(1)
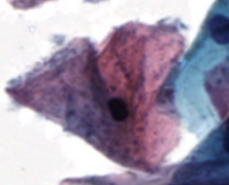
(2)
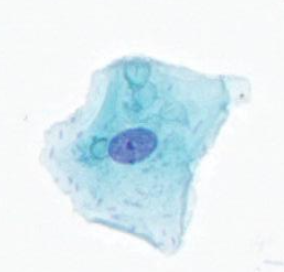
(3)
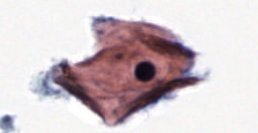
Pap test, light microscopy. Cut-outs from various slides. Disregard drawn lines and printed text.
Image 1: superficial squamous cell(s)
Image 2: intermediate squamous cell(s)
Image 3: superficial squamous cell(s)